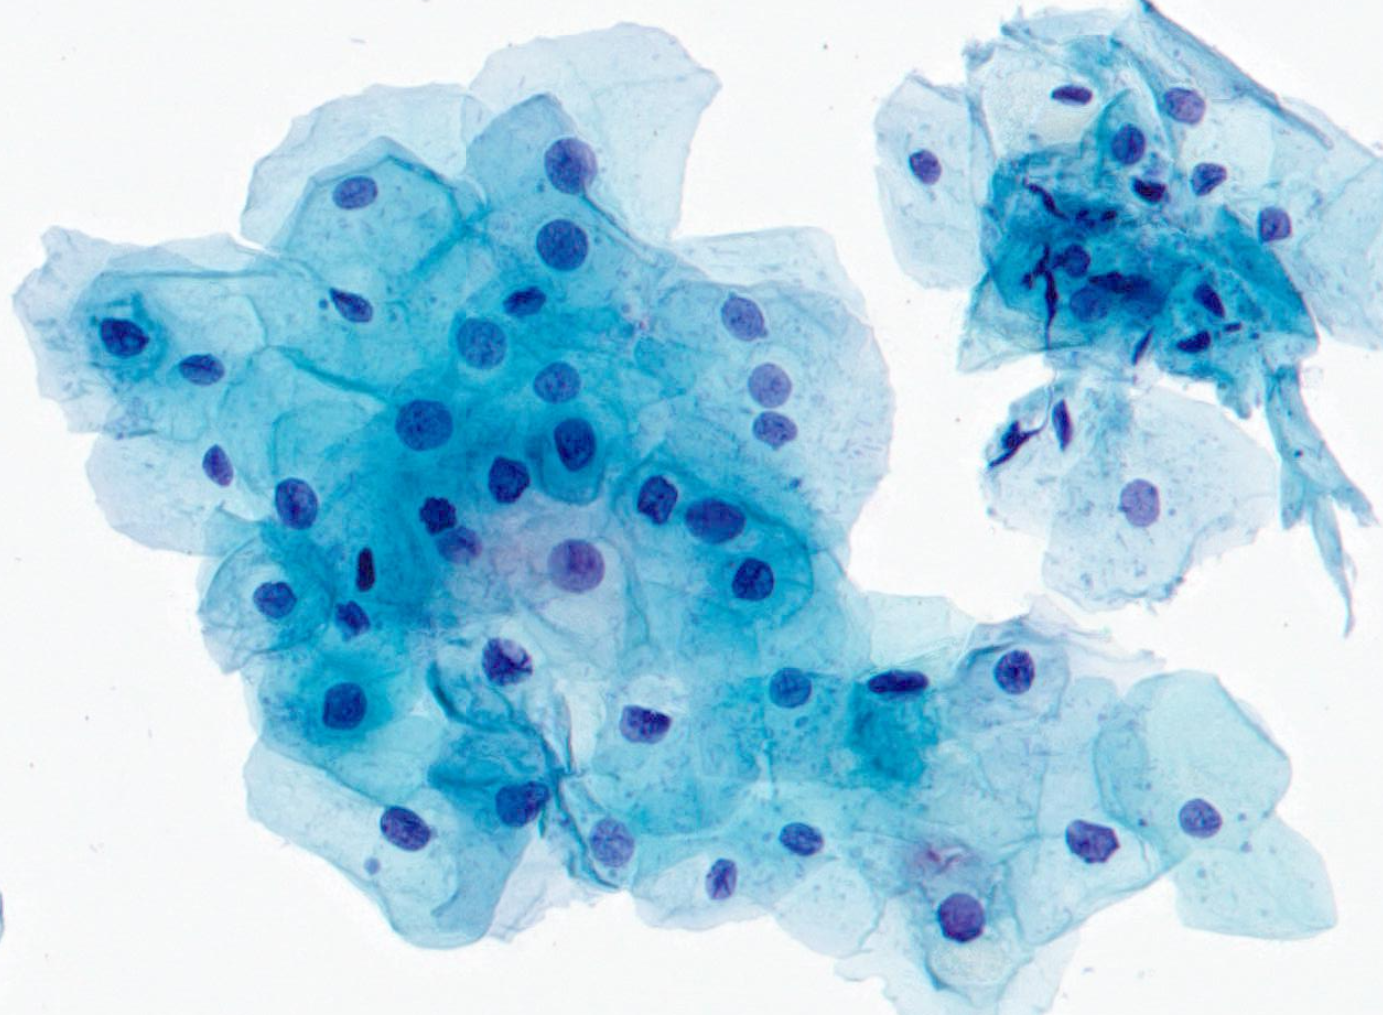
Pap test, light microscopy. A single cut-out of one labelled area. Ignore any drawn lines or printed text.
Intermediate squamous cell(s). Category: normal cellular component.